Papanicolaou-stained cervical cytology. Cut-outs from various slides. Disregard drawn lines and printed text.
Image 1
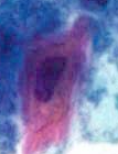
Interpretation: atypical squamous cells of undetermined significance (ASC-US).
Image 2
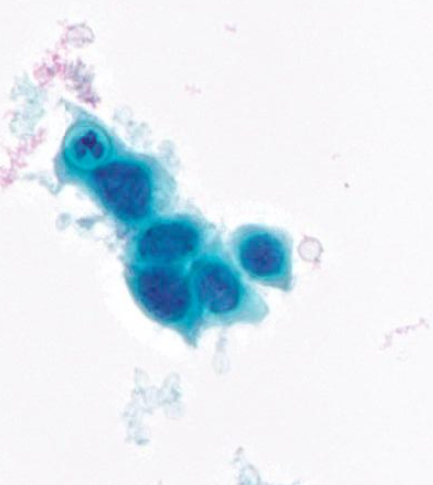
High-grade squamous intraepithelial lesion (HSIL). Category: epithelial cell abnormality, squamous.
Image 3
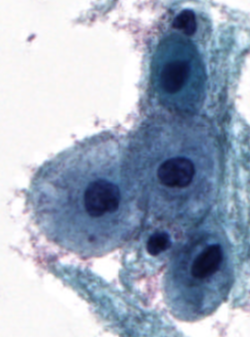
Seen here: parabasal cell(s) (category: normal cellular component).
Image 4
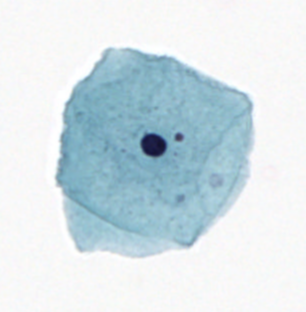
The finding here is superficial squamous cell(s).
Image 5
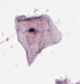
Read as superficial squamous cell(s).
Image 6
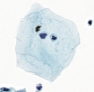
The finding here is superficial squamous cell(s).
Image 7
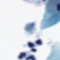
Read as Trichomonas vaginalis.
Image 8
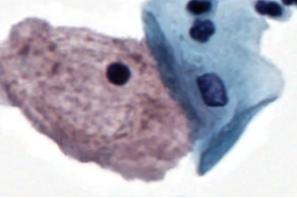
The finding here is superficial squamous cell(s).